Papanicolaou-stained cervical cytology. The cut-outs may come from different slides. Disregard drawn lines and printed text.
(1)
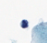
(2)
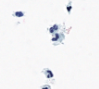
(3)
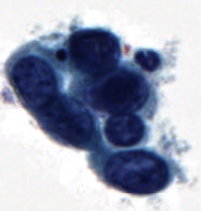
Image 1: neutrophil(s)
Image 2: neutrophil(s)
Image 3: ASC-H